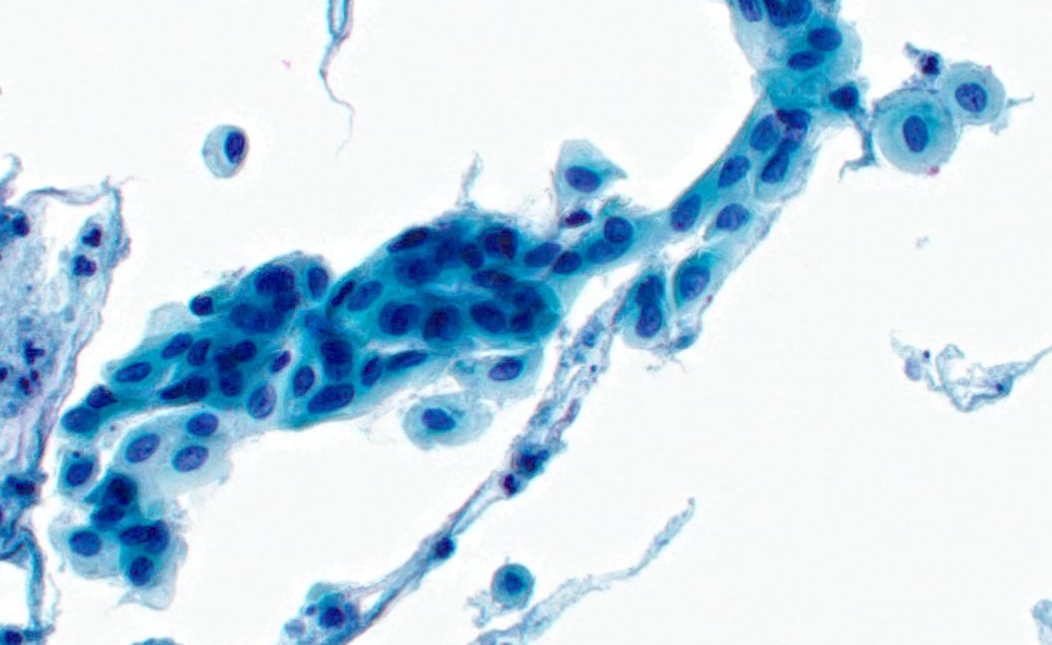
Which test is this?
Gynecologic cytology (Pap test).
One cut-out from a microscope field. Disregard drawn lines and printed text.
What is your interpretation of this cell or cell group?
This shows parabasal cell(s).